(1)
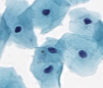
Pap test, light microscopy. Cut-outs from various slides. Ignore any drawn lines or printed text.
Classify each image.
Intermediate squamous cell(s).
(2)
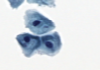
This shows squamous metaplasia.